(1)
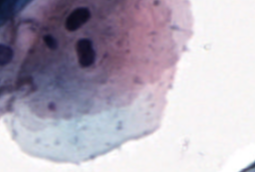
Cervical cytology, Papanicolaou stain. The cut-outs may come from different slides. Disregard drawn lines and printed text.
The finding here is superficial squamous cell(s).
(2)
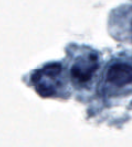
Interpretation: neutrophil(s).
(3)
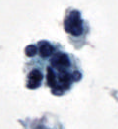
Interpretation: neutrophil(s).
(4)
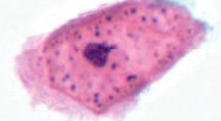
Read as superficial squamous cell(s).
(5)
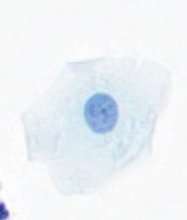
Intermediate squamous cell(s). Category: normal cellular component.